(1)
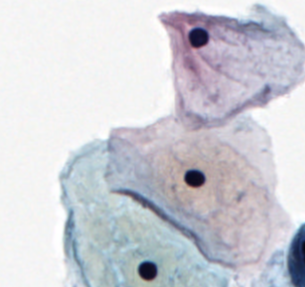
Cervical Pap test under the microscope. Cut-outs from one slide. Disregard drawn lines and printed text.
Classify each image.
Seen here: superficial squamous cell(s) (category: normal cellular component).
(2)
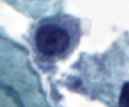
Squamous metaplasia. Category: non-neoplastic finding.
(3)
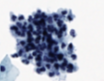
Polymorphonuclear neutrophil(s).